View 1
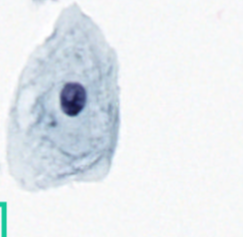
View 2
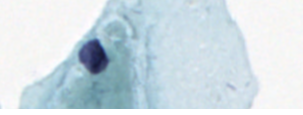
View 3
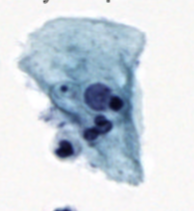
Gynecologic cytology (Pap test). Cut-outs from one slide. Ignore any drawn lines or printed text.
View 1: intermediate squamous cell(s)
View 2: intermediate squamous cell(s)
View 3: intermediate squamous cell(s)